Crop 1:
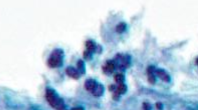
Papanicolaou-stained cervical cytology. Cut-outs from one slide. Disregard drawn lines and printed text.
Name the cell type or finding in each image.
Read as polymorphonuclear neutrophil(s).
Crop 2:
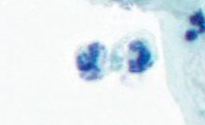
The finding here is polymorphonuclear neutrophil(s).
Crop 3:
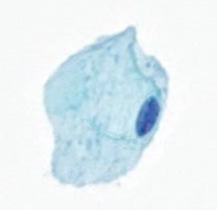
Seen here: intermediate squamous cell(s) (category: normal cellular component).
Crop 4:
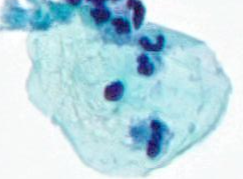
Seen here: superficial squamous cell(s) (category: normal cellular component).
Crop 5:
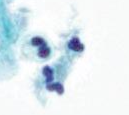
Read as polymorphonuclear neutrophil(s).
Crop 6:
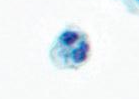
This shows polymorphonuclear neutrophil(s).